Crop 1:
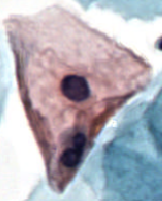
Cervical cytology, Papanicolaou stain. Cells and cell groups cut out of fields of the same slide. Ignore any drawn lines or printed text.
{"finding": "keratotic change", "category": "non-neoplastic finding"}
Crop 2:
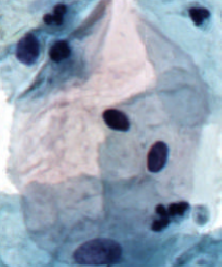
{"finding": "squamous metaplasia", "category": "non-neoplastic finding"}
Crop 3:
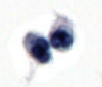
{"finding": "neutrophil(s)"}
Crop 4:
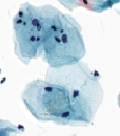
{"finding": "intermediate squamous cell(s)", "category": "normal cellular component"}
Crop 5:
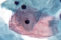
{"finding": "superficial squamous cell(s)", "category": "normal cellular component"}